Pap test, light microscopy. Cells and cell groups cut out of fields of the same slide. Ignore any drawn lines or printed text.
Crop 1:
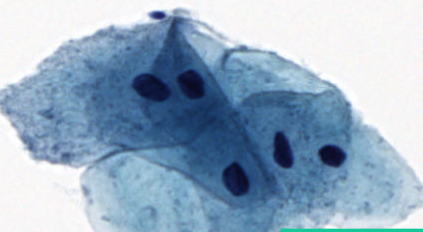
Finding: intermediate squamous cell(s)
Category: normal cellular component
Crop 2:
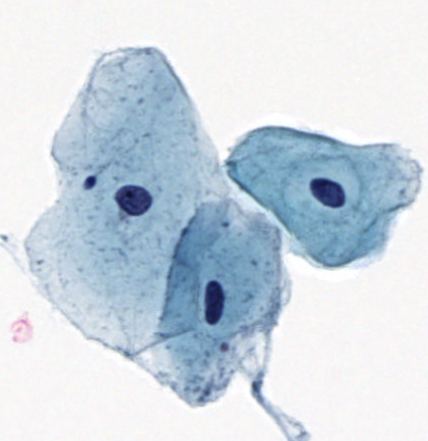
Finding: intermediate squamous cell(s)
Category: normal cellular component
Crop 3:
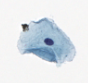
Finding: intermediate squamous cell(s)
Category: normal cellular component